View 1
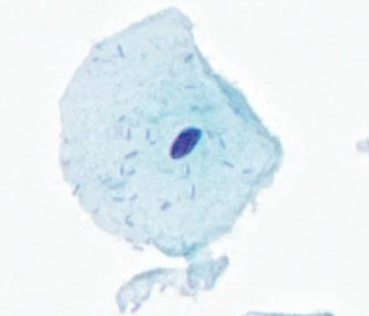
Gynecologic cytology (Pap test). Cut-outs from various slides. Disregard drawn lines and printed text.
Read as superficial squamous cell(s).
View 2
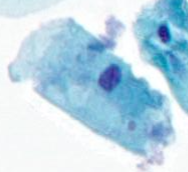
The finding here is intermediate squamous cell(s).
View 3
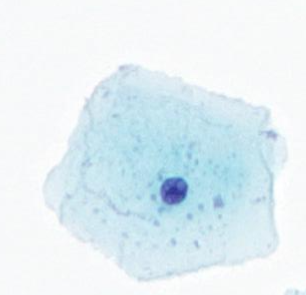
Seen here: intermediate squamous cell(s) (category: normal cellular component).
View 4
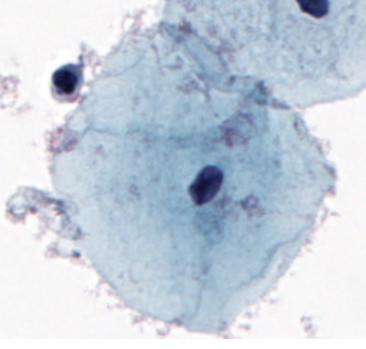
This shows intermediate squamous cell(s).
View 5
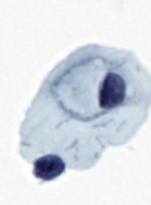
Read as intermediate squamous cell(s).